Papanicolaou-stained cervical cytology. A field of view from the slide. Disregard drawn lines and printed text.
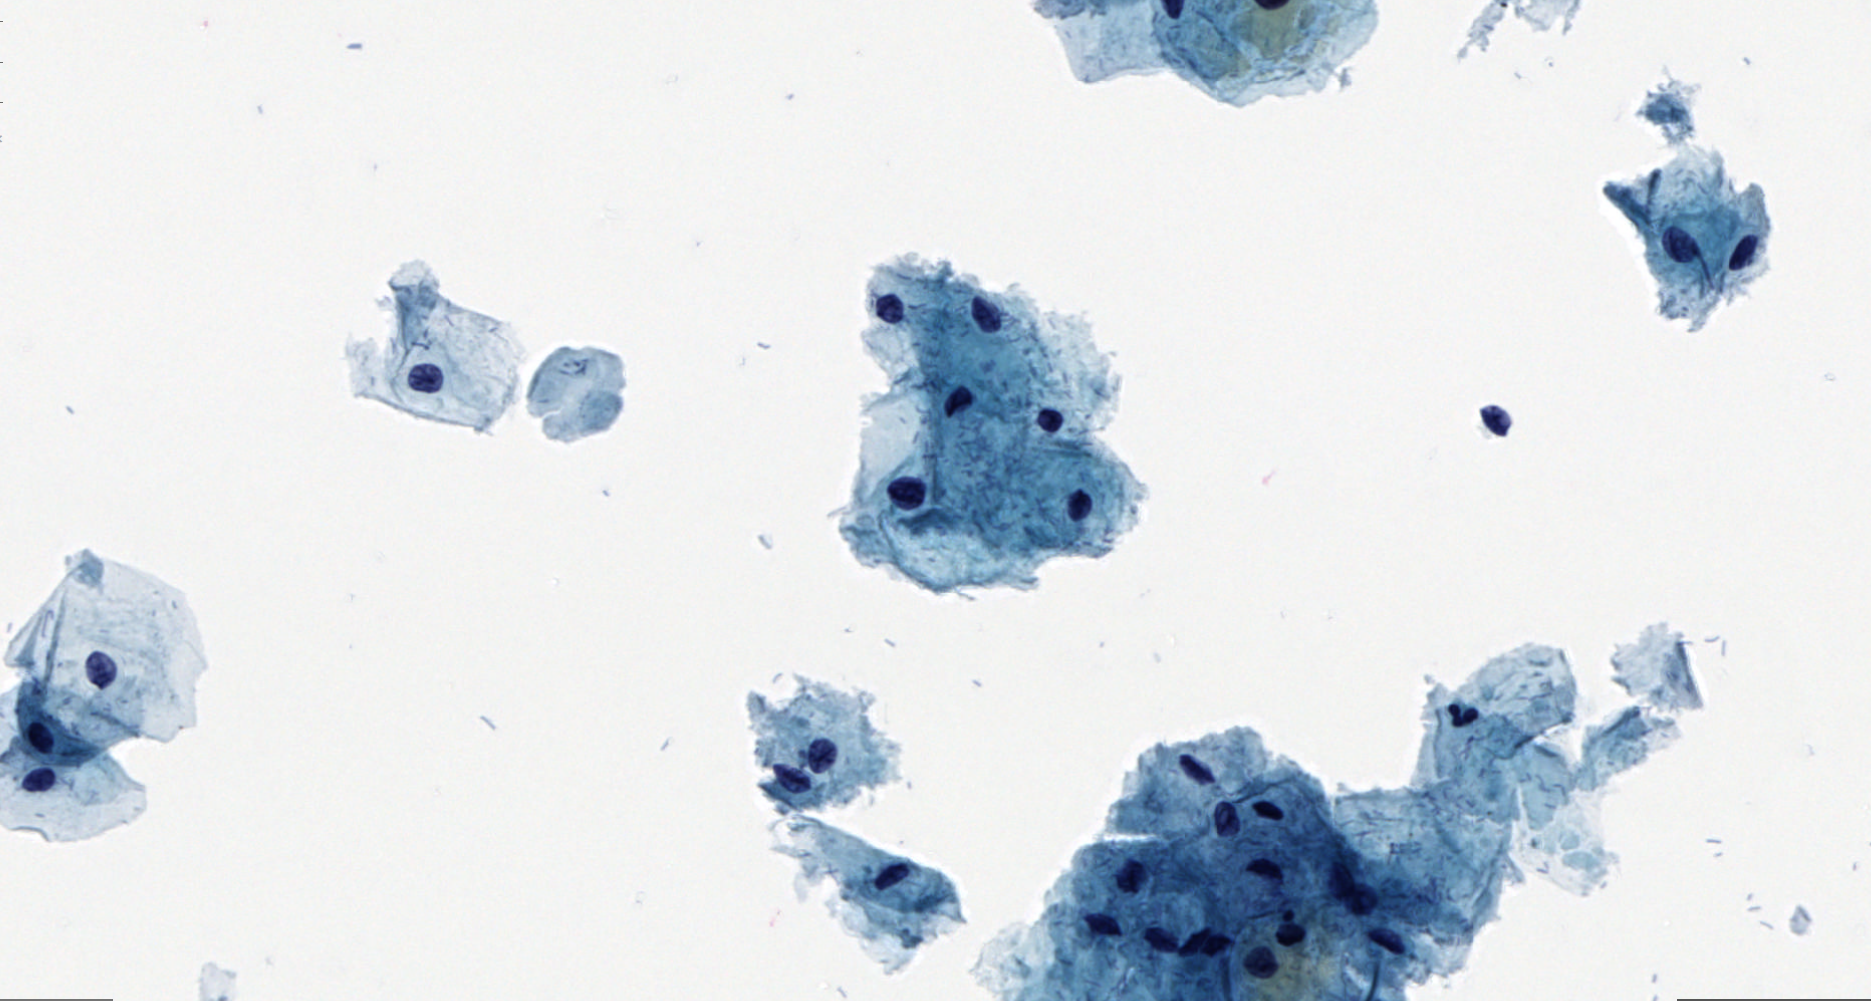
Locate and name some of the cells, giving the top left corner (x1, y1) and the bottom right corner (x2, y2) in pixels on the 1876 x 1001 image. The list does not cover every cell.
- x1=321, y1=237, x2=538, y2=478: intermediate squamous cell(s)